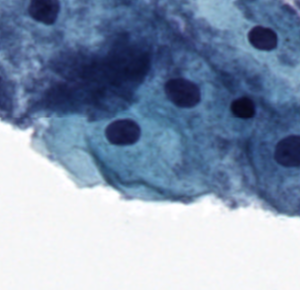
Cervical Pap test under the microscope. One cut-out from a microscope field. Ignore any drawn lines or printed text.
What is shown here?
Seen here: shift in flora suggestive of bacterial vaginosis (category: organism).